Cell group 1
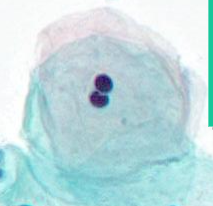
Gynecologic cytology (Pap test).
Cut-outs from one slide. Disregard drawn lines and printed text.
Finding: superficial squamous cell(s)
Category: normal cellular component
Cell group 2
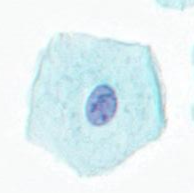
Finding: intermediate squamous cell(s)
Category: normal cellular component
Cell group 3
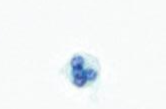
Finding: polymorphonuclear neutrophil(s)
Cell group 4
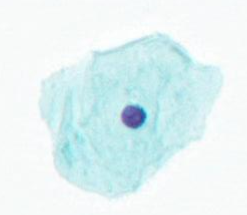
Finding: superficial squamous cell(s)
Category: normal cellular component
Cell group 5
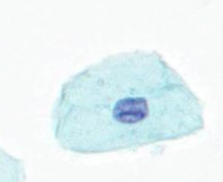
Finding: intermediate squamous cell(s)
Category: normal cellular component
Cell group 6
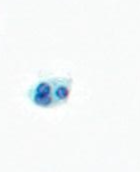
Finding: polymorphonuclear neutrophil(s)